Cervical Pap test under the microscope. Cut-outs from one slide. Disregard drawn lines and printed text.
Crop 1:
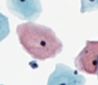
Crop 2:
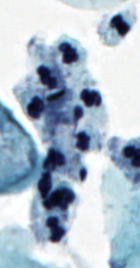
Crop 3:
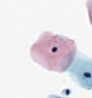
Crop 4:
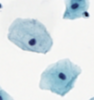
Crop 1: superficial squamous cell(s)
Crop 2: polymorphonuclear neutrophil(s)
Crop 3: superficial squamous cell(s)
Crop 4: intermediate squamous cell(s)